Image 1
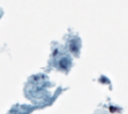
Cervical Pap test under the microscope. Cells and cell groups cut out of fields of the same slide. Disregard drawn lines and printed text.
Trichomonas vaginalis.
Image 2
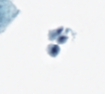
The finding here is Trichomonas vaginalis.
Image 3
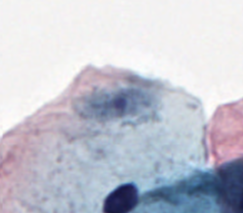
Read as Trichomonas vaginalis.
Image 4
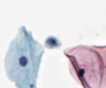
Trichomonas vaginalis. Category: organism.
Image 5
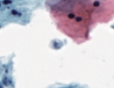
Interpretation: Trichomonas vaginalis.